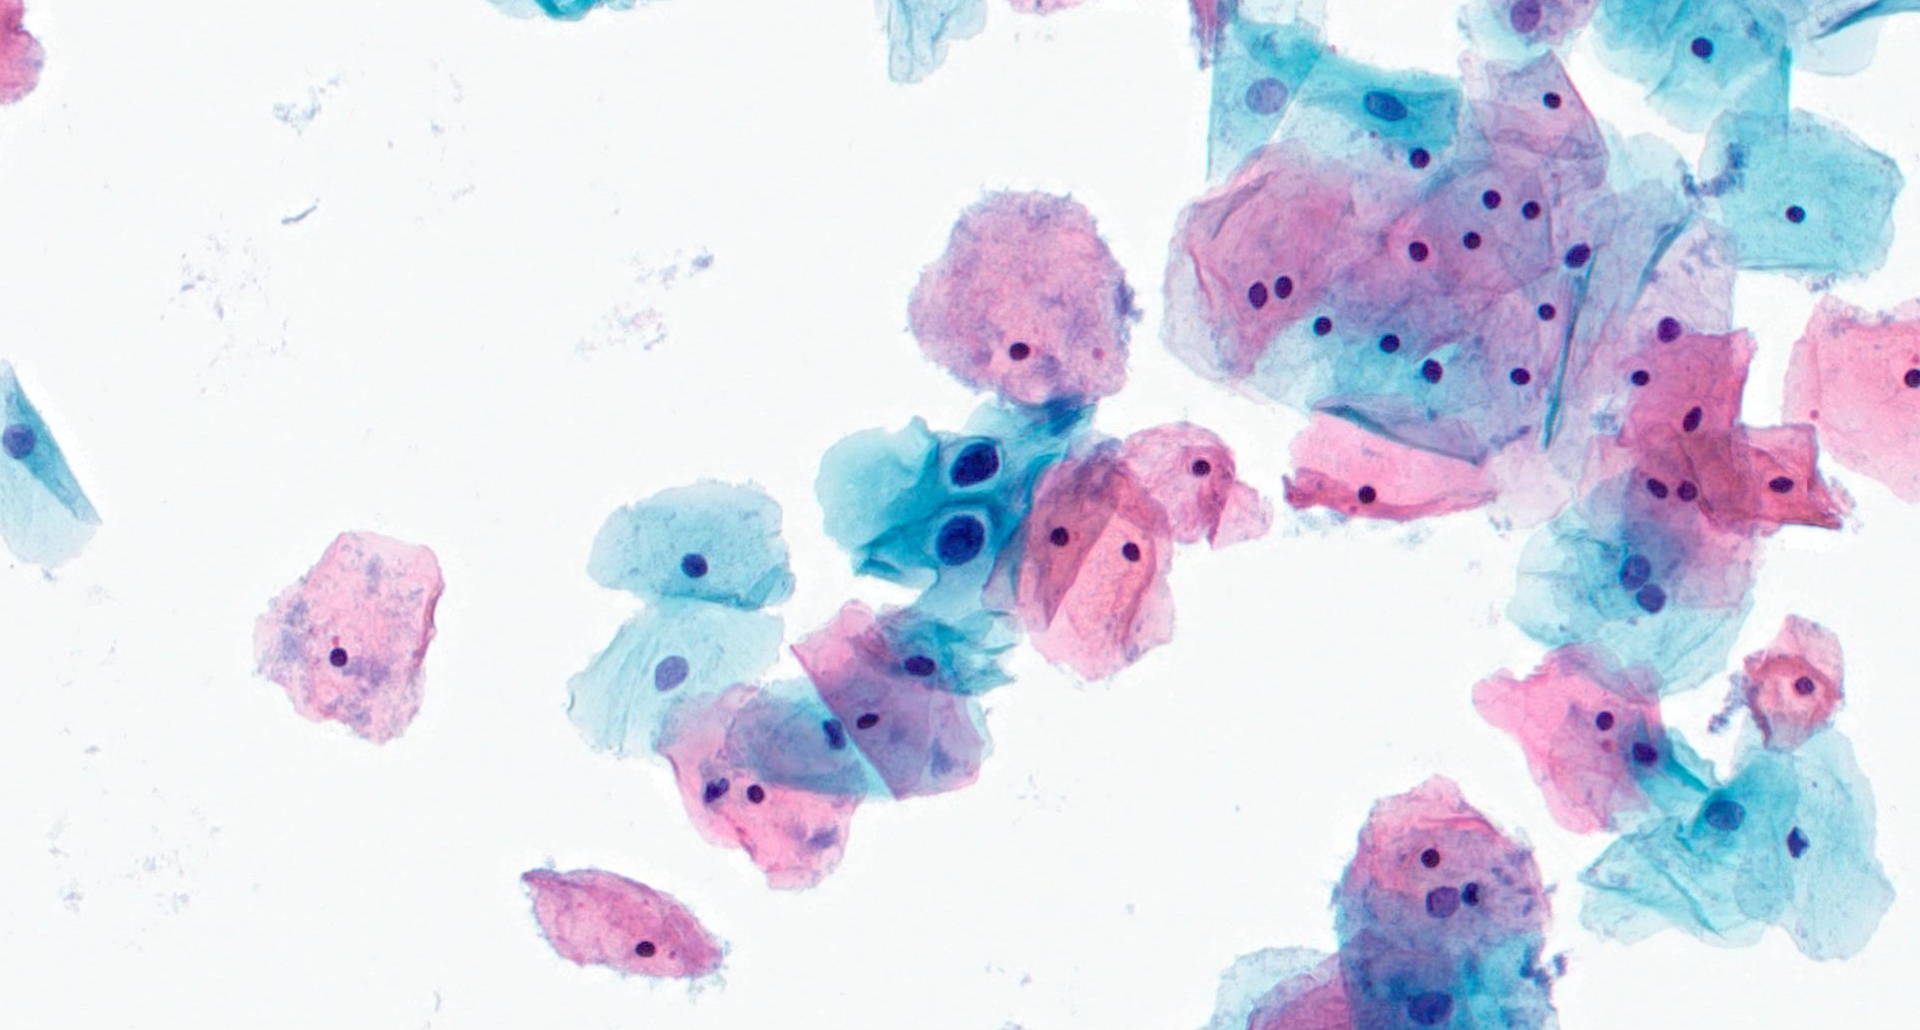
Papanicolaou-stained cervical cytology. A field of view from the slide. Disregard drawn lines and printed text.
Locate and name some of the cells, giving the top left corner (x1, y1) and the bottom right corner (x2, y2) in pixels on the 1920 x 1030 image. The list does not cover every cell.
Superficial squamous cell(s) at x1=230, y1=518, x2=469, y2=751
Superficial squamous cell(s) at x1=505, y1=843, x2=756, y2=1010
Intermediate squamous cell(s) at x1=526, y1=435, x2=810, y2=782
Low-grade squamous intraepithelial lesion (LSIL) at x1=776, y1=385, x2=1085, y2=667
Superficial squamous cell(s) at x1=884, y1=175, x2=1157, y2=424
Superficial squamous cell(s) at x1=1281, y1=397, x2=1498, y2=539